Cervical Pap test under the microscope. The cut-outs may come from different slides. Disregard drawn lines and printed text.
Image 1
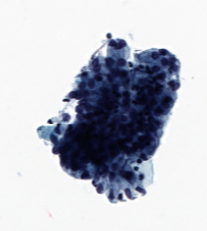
The finding here is ASC-US.
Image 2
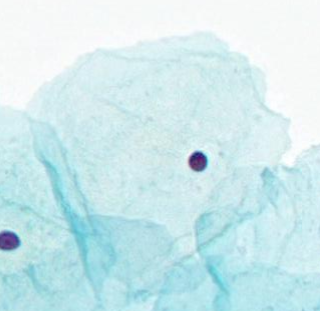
Seen here: superficial squamous cell(s) (category: normal cellular component).
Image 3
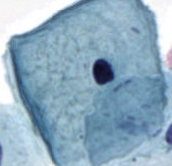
Read as superficial squamous cell(s).
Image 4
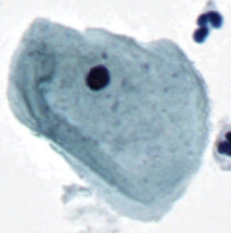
Superficial squamous cell(s). Category: normal cellular component.
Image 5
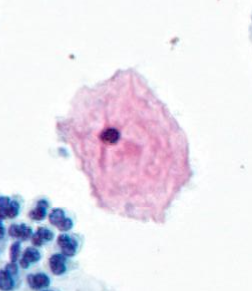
Superficial squamous cell(s). Category: normal cellular component.